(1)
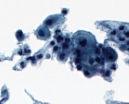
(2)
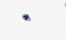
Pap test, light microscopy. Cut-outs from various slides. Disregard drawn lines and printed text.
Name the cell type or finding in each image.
Image 1: parabasal cell(s)
Image 2: polymorphonuclear neutrophil(s)